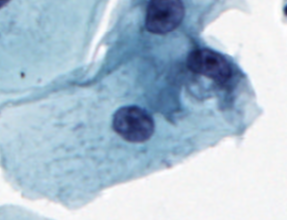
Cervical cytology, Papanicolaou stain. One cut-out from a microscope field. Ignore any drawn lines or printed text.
Intermediate squamous cell(s). Category: normal cellular component.